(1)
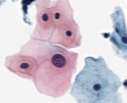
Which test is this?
Gynecologic cytology (Pap test).
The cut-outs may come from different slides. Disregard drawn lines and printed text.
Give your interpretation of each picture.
Interpretation: atypical squamous cells of undetermined significance (ASC-US).
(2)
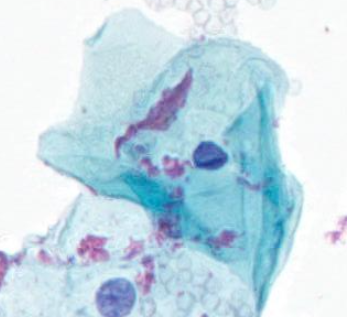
This shows intermediate squamous cell(s).
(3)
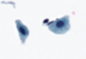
The finding here is squamous metaplasia.
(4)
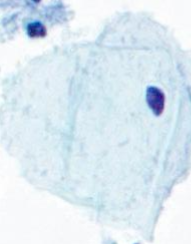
Read as superficial squamous cell(s).
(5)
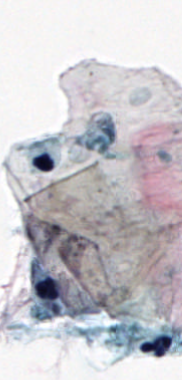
Seen here: superficial squamous cell(s) (category: normal cellular component).